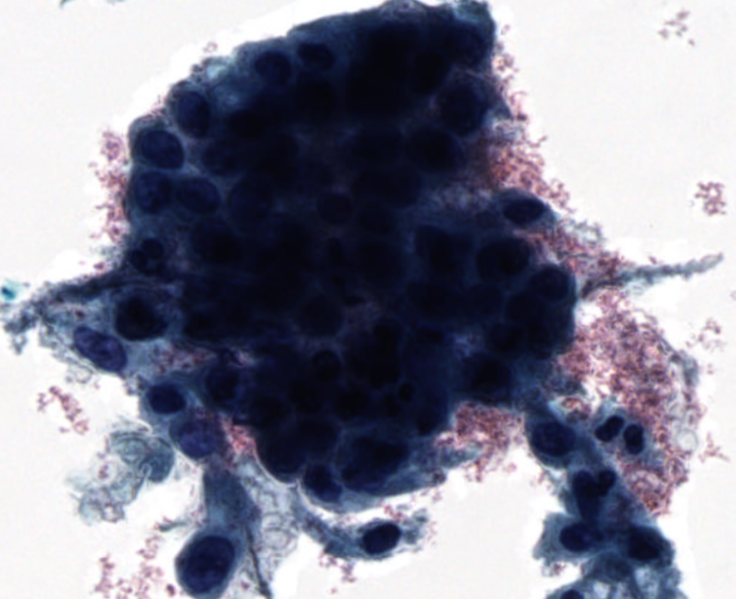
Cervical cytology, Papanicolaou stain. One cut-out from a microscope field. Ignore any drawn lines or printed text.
Finding: endocervical glandular cell(s)
Category: normal cellular component